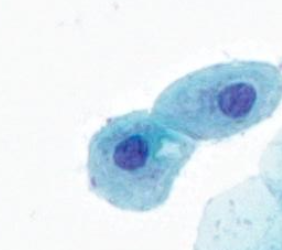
Papanicolaou-stained cervical cytology.
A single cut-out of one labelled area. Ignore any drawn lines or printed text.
Squamous metaplasia. Category: non-neoplastic finding.